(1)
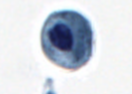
Cervical Pap test under the microscope.
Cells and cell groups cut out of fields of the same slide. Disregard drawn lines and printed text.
Finding: squamous metaplasia
Category: non-neoplastic finding
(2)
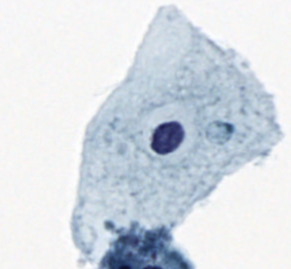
Finding: intermediate squamous cell(s)
Category: normal cellular component
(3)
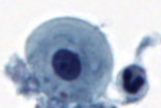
Finding: squamous metaplasia
Category: non-neoplastic finding